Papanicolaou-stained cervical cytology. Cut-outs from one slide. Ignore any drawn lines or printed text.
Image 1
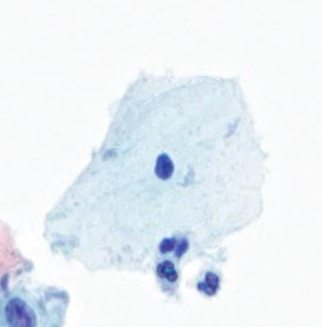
Seen here: superficial squamous cell(s) (category: normal cellular component).
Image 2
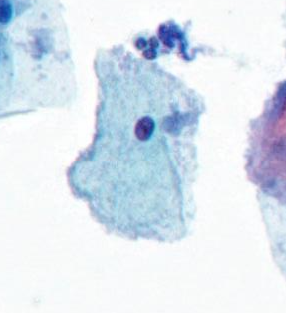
Shift in flora suggestive of bacterial vaginosis.